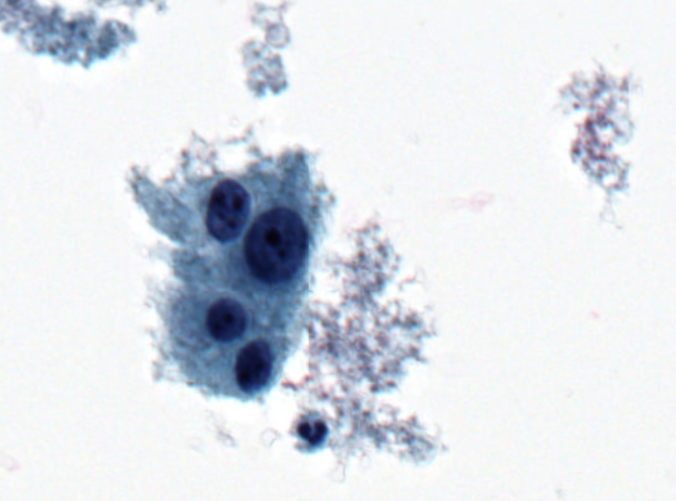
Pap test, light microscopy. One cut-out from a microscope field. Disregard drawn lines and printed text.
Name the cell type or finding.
Interpretation: endocervical glandular cell(s).